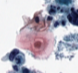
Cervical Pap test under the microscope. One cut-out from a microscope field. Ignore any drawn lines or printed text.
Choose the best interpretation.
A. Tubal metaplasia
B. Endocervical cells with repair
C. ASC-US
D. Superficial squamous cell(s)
D. Superficial squamous cell(s)